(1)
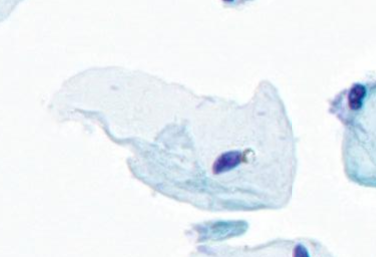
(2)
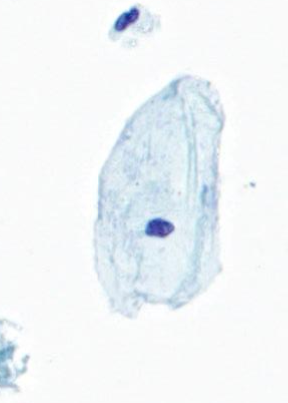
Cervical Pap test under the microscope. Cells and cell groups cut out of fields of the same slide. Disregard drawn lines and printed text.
Image 1: superficial squamous cell(s)
Image 2: superficial squamous cell(s)